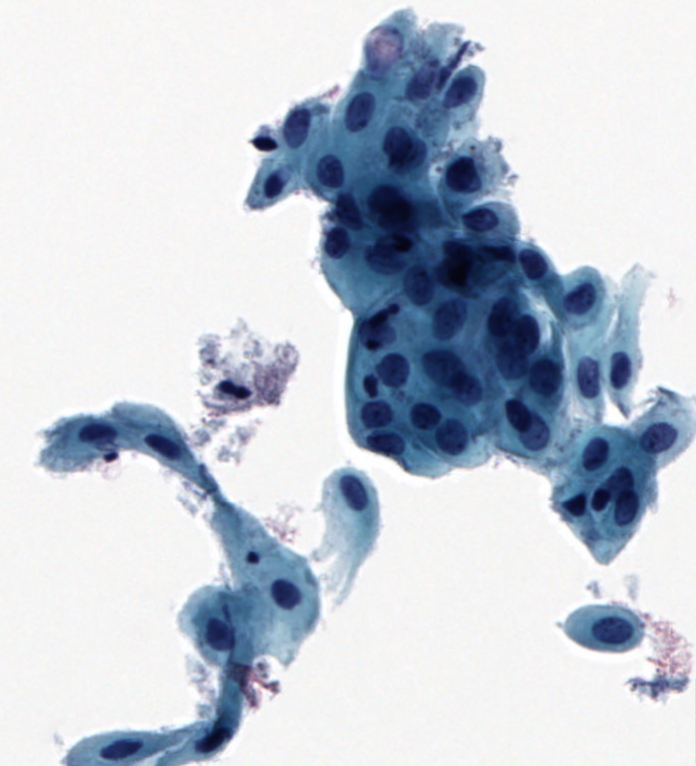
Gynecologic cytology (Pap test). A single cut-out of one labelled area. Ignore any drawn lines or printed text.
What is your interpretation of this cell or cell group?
Read as squamous metaplasia.